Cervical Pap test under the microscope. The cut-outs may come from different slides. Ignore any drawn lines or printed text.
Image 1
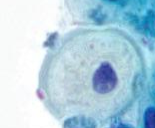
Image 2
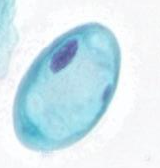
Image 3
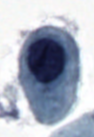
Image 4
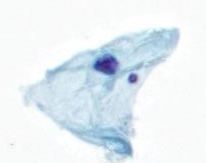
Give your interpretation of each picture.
Image 1: intermediate squamous cell(s)
Image 2: atypical squamous cells of undetermined significance (ASC-US)
Image 3: ASC-H
Image 4: intermediate squamous cell(s)